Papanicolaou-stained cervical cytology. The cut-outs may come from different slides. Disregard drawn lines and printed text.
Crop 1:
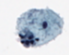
{"finding": "intermediate squamous cell(s)", "category": "normal cellular component"}
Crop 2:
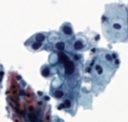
{"finding": "ASC-H", "category": "epithelial cell abnormality, squamous"}
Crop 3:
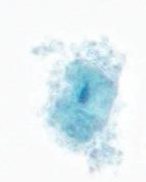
{"finding": "Trichomonas vaginalis", "category": "organism"}
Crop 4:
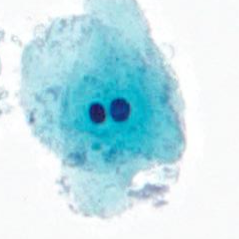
{"finding": "superficial squamous cell(s)", "category": "normal cellular component"}
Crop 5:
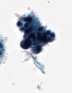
{"finding": "HSIL", "category": "epithelial cell abnormality, squamous"}
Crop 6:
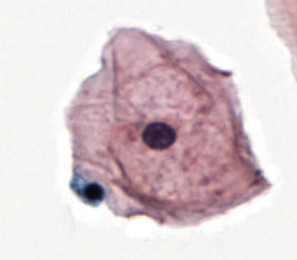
{"finding": "superficial squamous cell(s)", "category": "normal cellular component"}